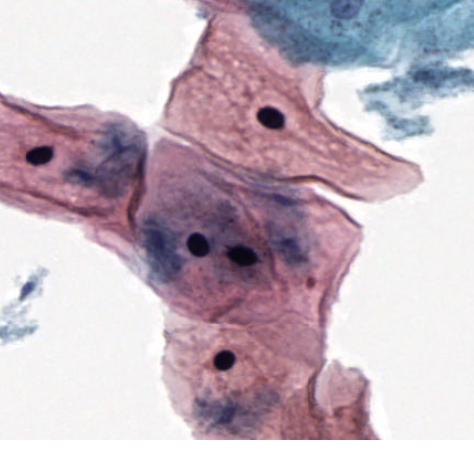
Pap test, light microscopy.
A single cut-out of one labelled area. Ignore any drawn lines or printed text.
{"finding": "superficial squamous cell(s)", "category": "normal cellular component"}